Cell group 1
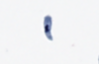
Cervical cytology, Papanicolaou stain.
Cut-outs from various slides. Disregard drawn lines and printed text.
{"finding": "endocervical cell(s)", "category": "normal cellular component"}
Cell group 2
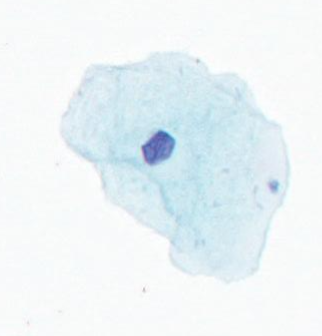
{"finding": "intermediate squamous cell(s)", "category": "normal cellular component"}
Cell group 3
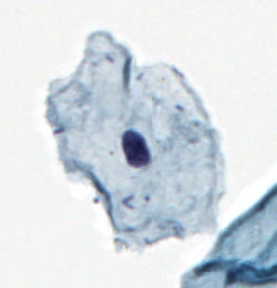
{"finding": "intermediate squamous cell(s)", "category": "normal cellular component"}
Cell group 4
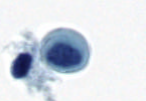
{"finding": "basal cell(s)", "category": "normal cellular component"}
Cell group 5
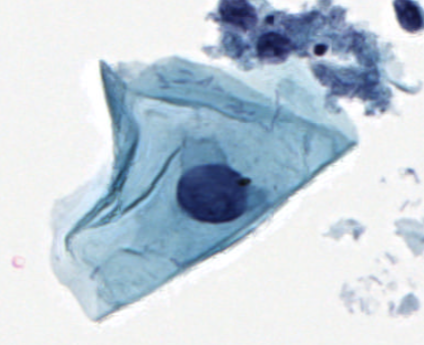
{"finding": "ASC-US", "category": "epithelial cell abnormality, squamous"}
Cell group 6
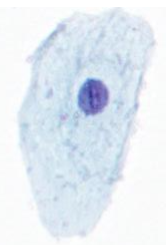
{"finding": "intermediate squamous cell(s)", "category": "normal cellular component"}